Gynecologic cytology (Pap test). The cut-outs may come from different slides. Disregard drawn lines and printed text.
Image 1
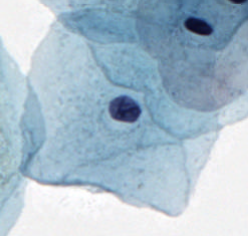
Intermediate squamous cell(s).
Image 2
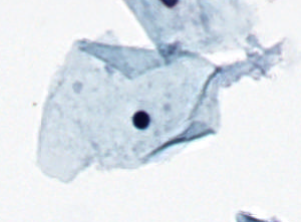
Interpretation: superficial squamous cell(s).
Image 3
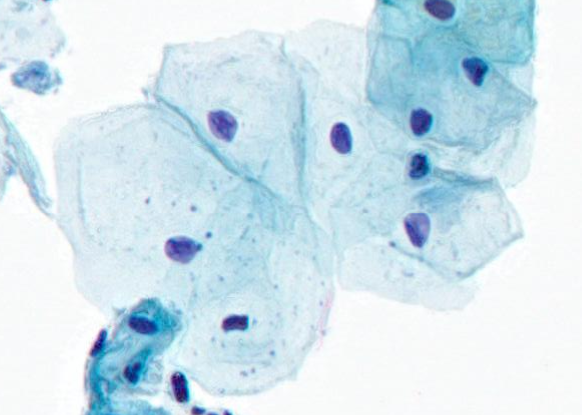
Seen here: intermediate squamous cell(s) (category: normal cellular component).
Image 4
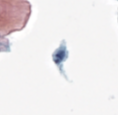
Trichomonas vaginalis. Category: organism.
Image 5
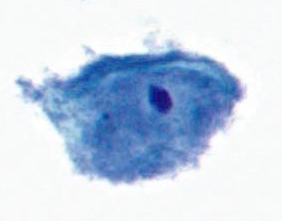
Interpretation: Gardnerella vaginalis (shift in flora suggestive of bacterial vaginosis).
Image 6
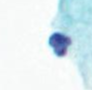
Polymorphonuclear neutrophil(s).